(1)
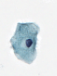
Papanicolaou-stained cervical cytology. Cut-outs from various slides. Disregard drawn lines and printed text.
Finding: intermediate squamous cell(s)
Category: normal cellular component
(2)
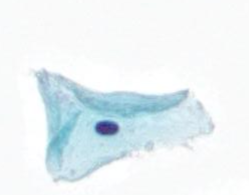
Finding: superficial squamous cell(s)
Category: normal cellular component
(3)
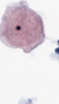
Finding: superficial squamous cell(s)
Category: normal cellular component
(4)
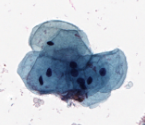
Finding: intermediate squamous cell(s)
Category: normal cellular component
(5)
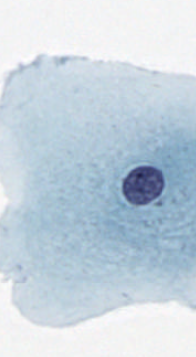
Finding: intermediate squamous cell(s)
Category: normal cellular component